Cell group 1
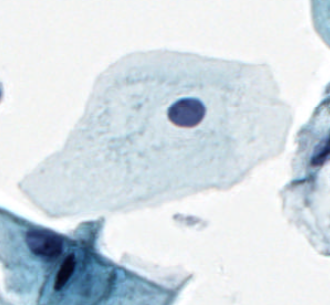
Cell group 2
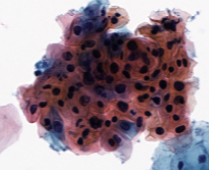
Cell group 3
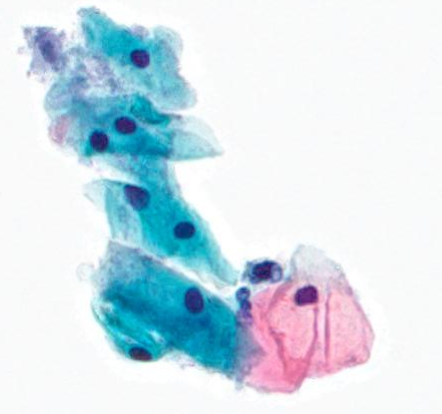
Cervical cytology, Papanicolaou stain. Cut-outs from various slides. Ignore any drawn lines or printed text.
Cell group 1: intermediate squamous cell(s)
Cell group 2: LSIL
Cell group 3: superficial squamous cell(s)